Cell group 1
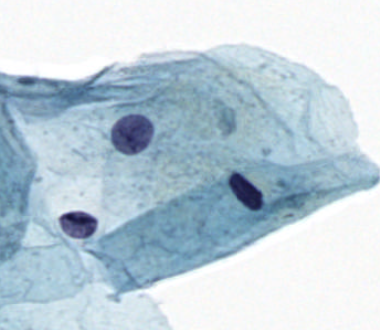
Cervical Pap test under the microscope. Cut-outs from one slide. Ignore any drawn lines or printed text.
Seen here: intermediate squamous cell(s) (category: normal cellular component).
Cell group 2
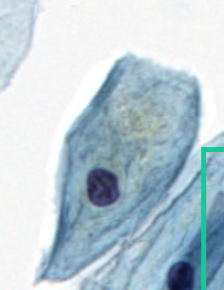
Seen here: intermediate squamous cell(s) (category: normal cellular component).
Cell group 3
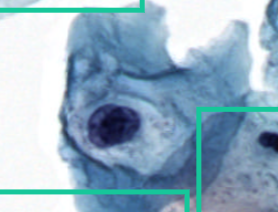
Seen here: low-grade squamous intraepithelial lesion (LSIL) (category: epithelial cell abnormality, squamous).
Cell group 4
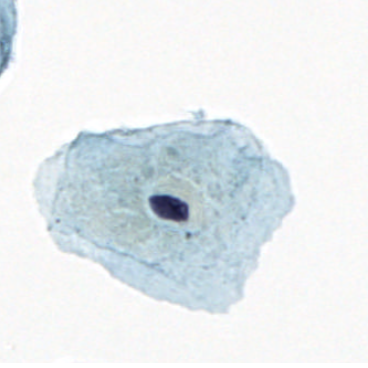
Intermediate squamous cell(s). Category: normal cellular component.
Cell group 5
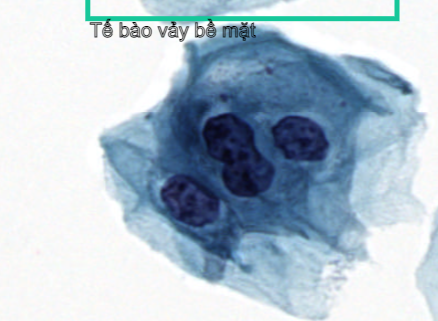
The finding here is low-grade squamous intraepithelial lesion (LSIL).
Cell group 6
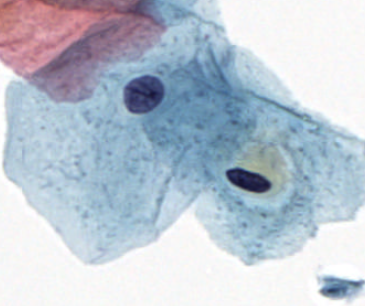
Interpretation: intermediate squamous cell(s).
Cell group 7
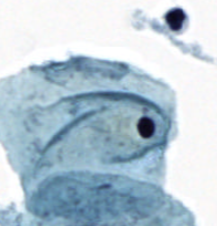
Interpretation: superficial squamous cell(s).
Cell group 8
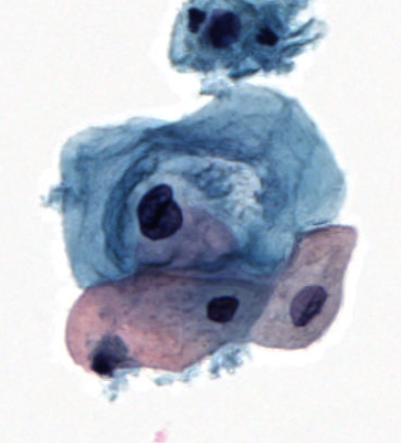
Seen here: low-grade squamous intraepithelial lesion (LSIL) (category: epithelial cell abnormality, squamous).